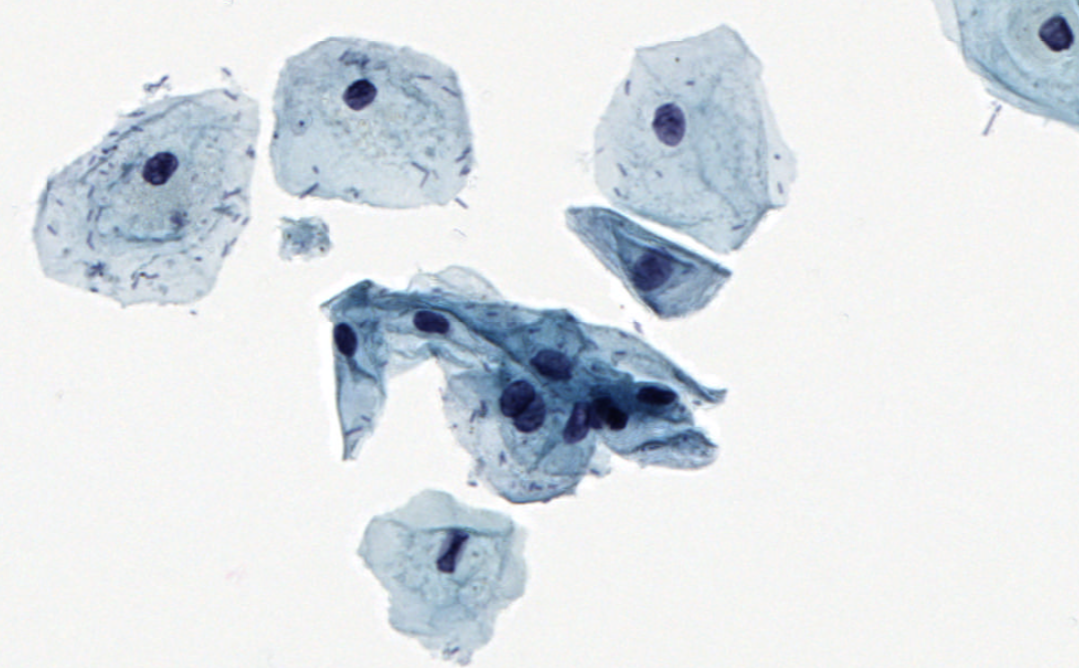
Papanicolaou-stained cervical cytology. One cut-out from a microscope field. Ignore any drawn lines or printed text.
{"finding": "intermediate squamous cell(s)", "category": "normal cellular component"}